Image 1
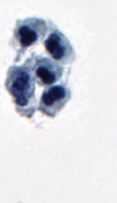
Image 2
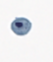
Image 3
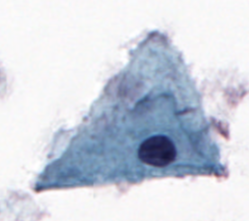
Pap test, light microscopy.
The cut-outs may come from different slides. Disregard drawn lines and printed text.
Image 1: polymorphonuclear neutrophil(s)
Image 2: squamous metaplasia
Image 3: intermediate squamous cell(s)